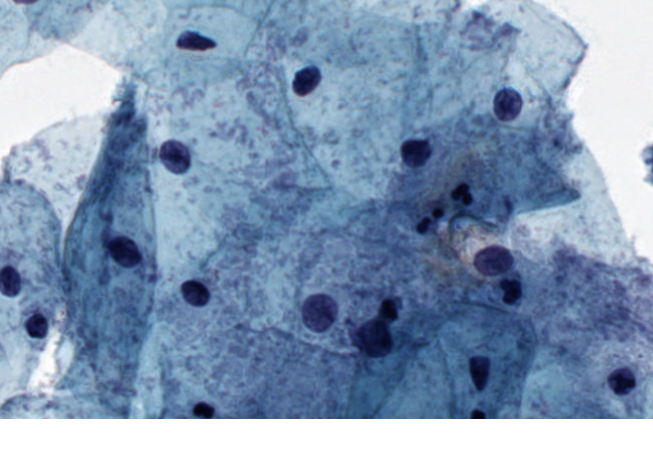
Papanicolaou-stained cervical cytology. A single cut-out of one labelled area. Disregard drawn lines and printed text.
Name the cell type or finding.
Gardnerella vaginalis. Category: organism.